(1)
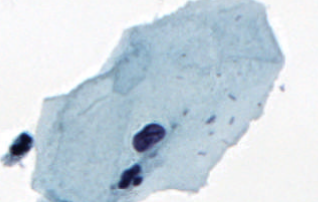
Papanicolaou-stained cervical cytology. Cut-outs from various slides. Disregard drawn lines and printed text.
Superficial squamous cell(s). Category: normal cellular component.
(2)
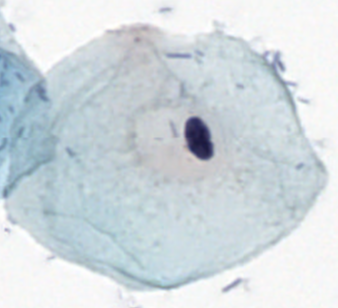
Seen here: superficial squamous cell(s) (category: normal cellular component).
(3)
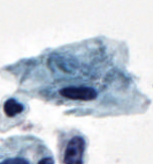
This shows intermediate squamous cell(s).
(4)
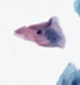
The finding here is superficial squamous cell(s).
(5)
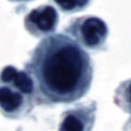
This shows atypical squamous cells, cannot exclude HSIL (ASC-H).